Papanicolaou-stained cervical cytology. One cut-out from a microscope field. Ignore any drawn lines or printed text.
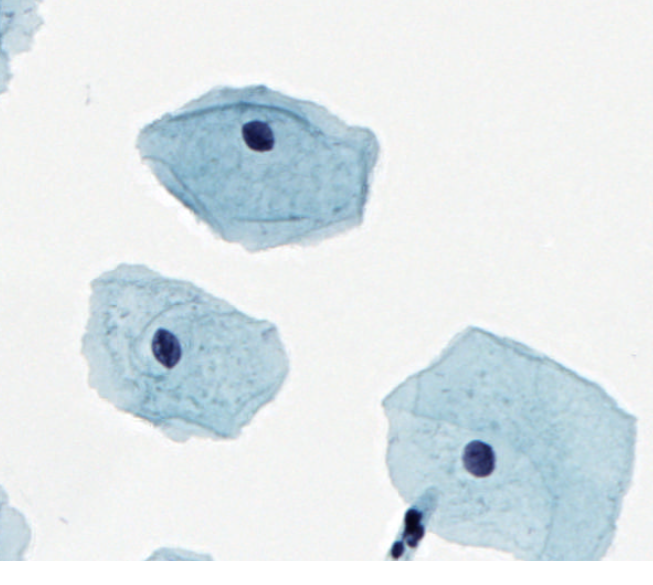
{"finding": "intermediate squamous cell(s)", "category": "normal cellular component"}